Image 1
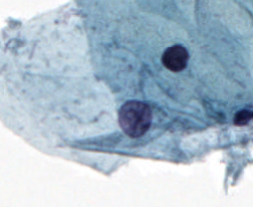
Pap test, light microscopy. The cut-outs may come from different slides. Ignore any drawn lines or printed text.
Interpretation: intermediate squamous cell(s).
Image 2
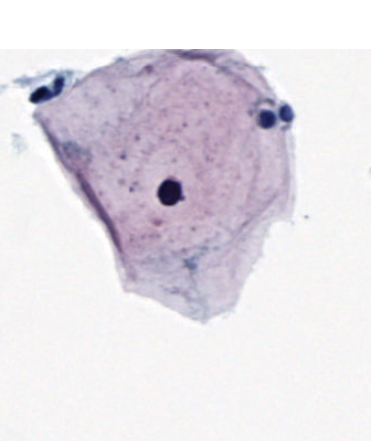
Interpretation: superficial squamous cell(s).
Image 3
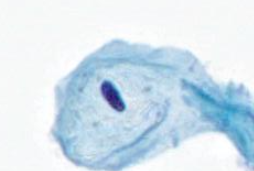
The finding here is superficial squamous cell(s).
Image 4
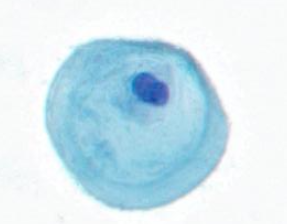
Seen here: intermediate squamous cell(s) (category: normal cellular component).
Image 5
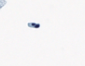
Read as neutrophil(s).
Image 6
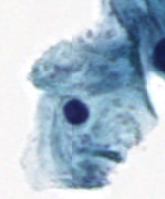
Intermediate squamous cell(s). Category: normal cellular component.
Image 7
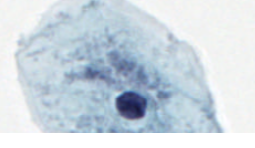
This shows intermediate squamous cell(s).
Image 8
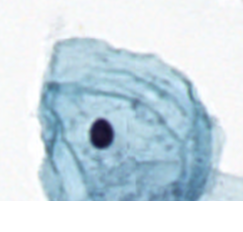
Interpretation: superficial squamous cell(s).